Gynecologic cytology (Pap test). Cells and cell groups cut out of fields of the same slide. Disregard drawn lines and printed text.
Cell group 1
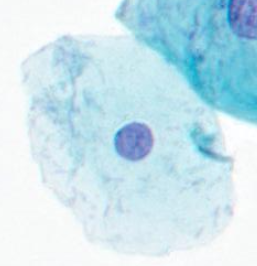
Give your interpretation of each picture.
Interpretation: intermediate squamous cell(s).
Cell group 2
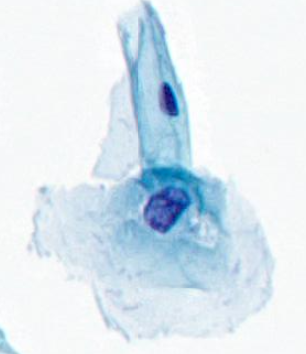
Interpretation: intermediate squamous cell(s).
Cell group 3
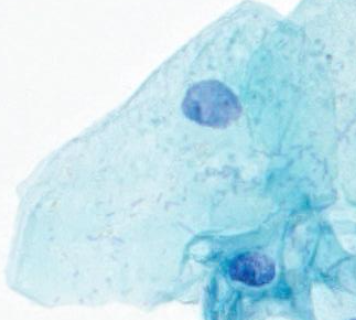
This shows intermediate squamous cell(s).
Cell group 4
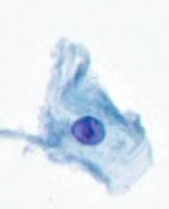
The finding here is intermediate squamous cell(s).
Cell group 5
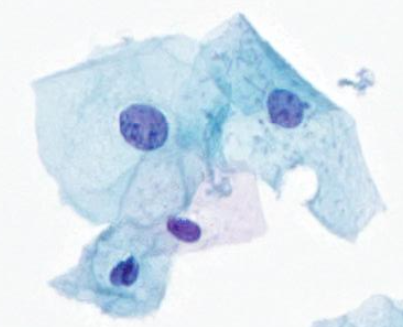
The finding here is intermediate squamous cell(s).
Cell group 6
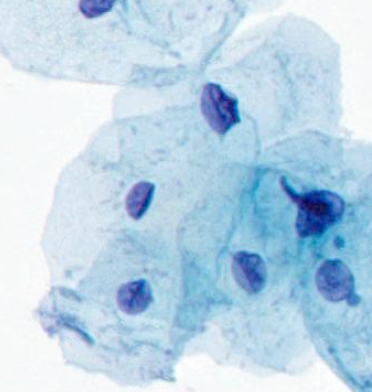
Seen here: intermediate squamous cell(s) (category: normal cellular component).
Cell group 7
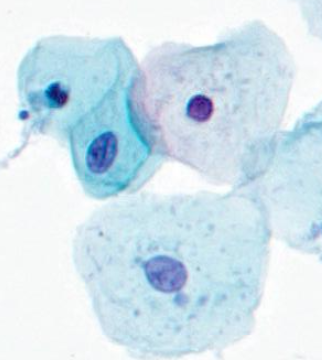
Seen here: intermediate squamous cell(s) (category: normal cellular component).
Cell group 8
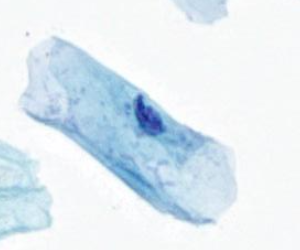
The finding here is intermediate squamous cell(s).